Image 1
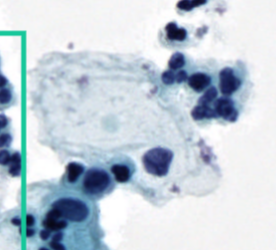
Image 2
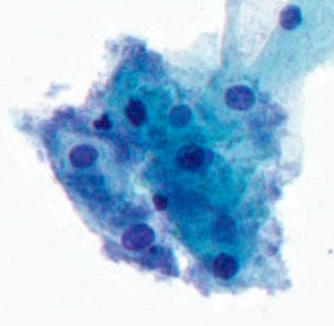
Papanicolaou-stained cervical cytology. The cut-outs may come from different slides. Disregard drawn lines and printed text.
Image 1: intermediate squamous cell(s)
Image 2: Gardnerella vaginalis (shift in flora suggestive of bacterial vaginosis)